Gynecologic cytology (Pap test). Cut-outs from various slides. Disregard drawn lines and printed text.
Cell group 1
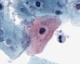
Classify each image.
Read as squamous cell(s) with a perinuclear halo.
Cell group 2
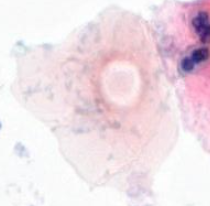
Seen here: superficial squamous cell(s) (category: normal cellular component).
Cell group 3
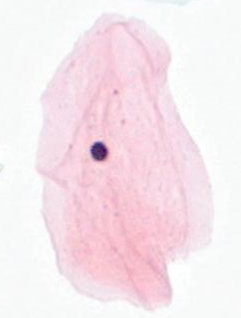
Superficial squamous cell(s). Category: normal cellular component.
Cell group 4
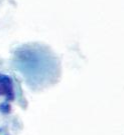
Trichomonas vaginalis. Category: organism.